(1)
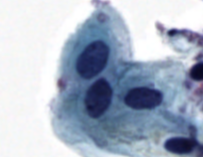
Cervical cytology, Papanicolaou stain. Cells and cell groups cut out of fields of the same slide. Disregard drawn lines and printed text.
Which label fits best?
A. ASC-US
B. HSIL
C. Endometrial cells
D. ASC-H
D. ASC-H
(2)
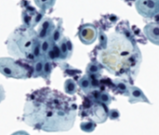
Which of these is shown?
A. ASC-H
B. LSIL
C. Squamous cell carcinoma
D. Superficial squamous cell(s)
A. ASC-H
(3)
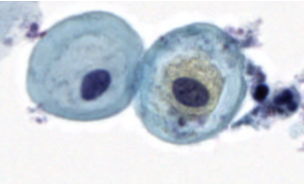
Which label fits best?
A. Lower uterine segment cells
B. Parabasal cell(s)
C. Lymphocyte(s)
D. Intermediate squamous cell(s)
B. Parabasal cell(s)